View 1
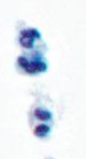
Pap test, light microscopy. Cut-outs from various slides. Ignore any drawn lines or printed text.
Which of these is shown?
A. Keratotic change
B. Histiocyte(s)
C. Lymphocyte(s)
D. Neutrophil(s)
D. Neutrophil(s)
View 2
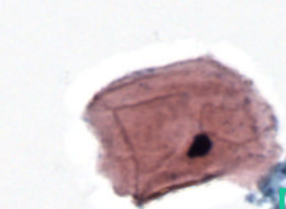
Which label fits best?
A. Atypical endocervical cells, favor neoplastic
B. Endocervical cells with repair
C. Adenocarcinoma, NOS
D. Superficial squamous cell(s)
D. Superficial squamous cell(s)